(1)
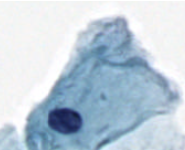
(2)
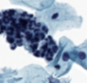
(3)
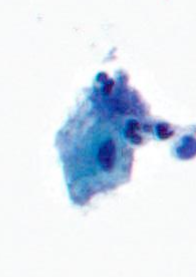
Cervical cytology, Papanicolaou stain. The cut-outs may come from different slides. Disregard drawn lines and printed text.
Image 1: intermediate squamous cell(s)
Image 2: polymorphonuclear neutrophil(s)
Image 3: Gardnerella vaginalis (shift in flora suggestive of bacterial vaginosis)